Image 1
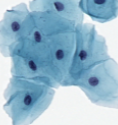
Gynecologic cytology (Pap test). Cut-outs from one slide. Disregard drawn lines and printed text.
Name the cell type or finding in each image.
This shows intermediate squamous cell(s).
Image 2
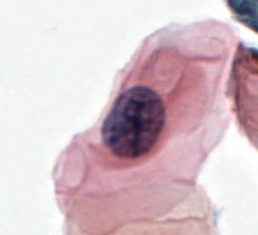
Read as ASC-US.
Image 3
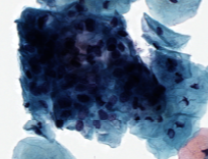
This shows endocervical cell(s).
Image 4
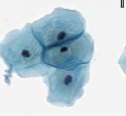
Read as intermediate squamous cell(s).
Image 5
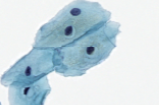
Intermediate squamous cell(s). Category: normal cellular component.